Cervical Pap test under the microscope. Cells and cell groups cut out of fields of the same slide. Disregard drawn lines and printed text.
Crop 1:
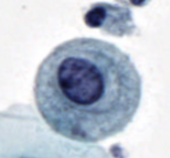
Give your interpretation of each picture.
Interpretation: ASC-US.
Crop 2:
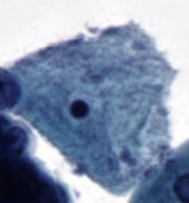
This shows Gardnerella vaginalis (shift in flora suggestive of bacterial vaginosis).
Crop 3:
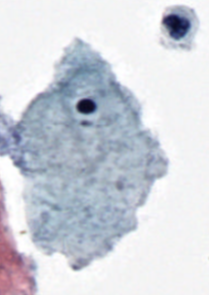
This shows Gardnerella vaginalis (shift in flora suggestive of bacterial vaginosis).
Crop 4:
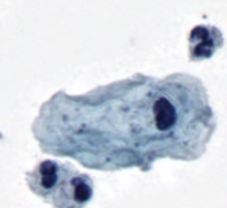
ASC-US. Category: epithelial cell abnormality, squamous.